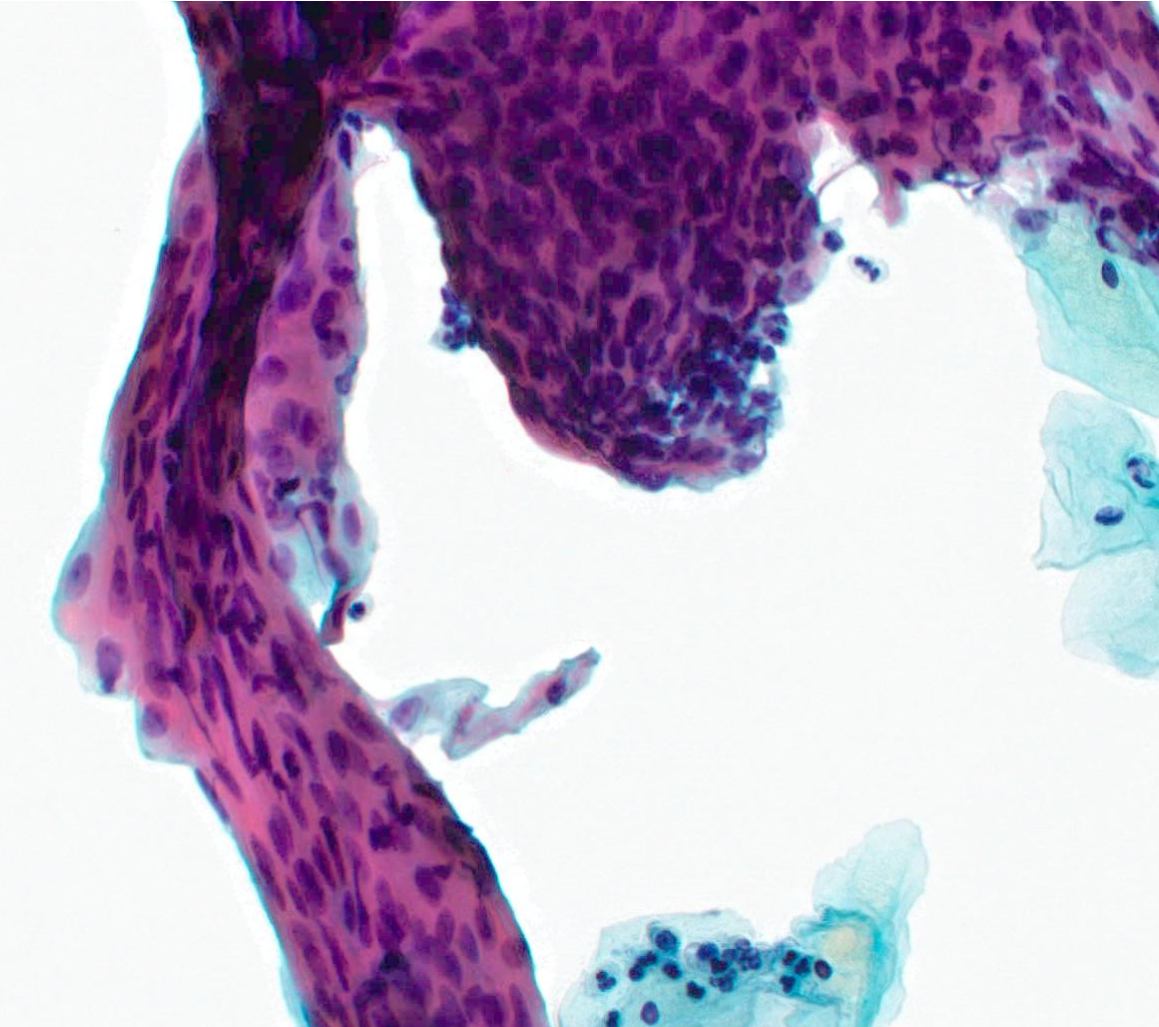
Pap test, light microscopy.
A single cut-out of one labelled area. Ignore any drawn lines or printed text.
{"finding": "squamous metaplasia", "category": "non-neoplastic finding"}